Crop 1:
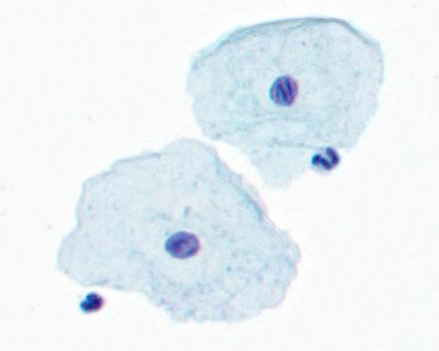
Cervical Pap test under the microscope.
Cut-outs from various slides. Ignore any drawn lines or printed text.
{"finding": "intermediate squamous cell(s)", "category": "normal cellular component"}
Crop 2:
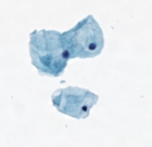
{"finding": "intermediate squamous cell(s)", "category": "normal cellular component"}
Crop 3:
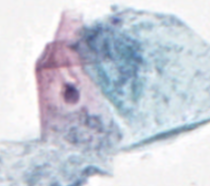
{"finding": "superficial squamous cell(s)", "category": "normal cellular component"}
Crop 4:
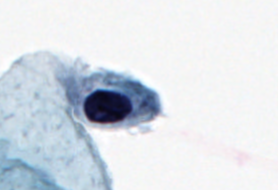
{"finding": "ASC-H", "category": "epithelial cell abnormality, squamous"}
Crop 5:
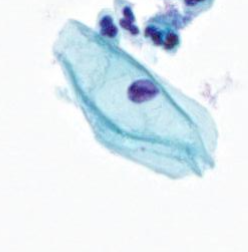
{"finding": "ASC-US", "category": "epithelial cell abnormality, squamous"}